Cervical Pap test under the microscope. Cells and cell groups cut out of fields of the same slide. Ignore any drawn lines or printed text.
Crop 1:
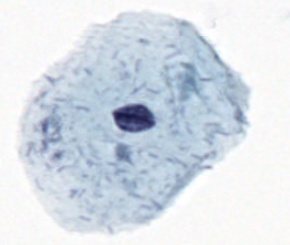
Finding: intermediate squamous cell(s)
Category: normal cellular component
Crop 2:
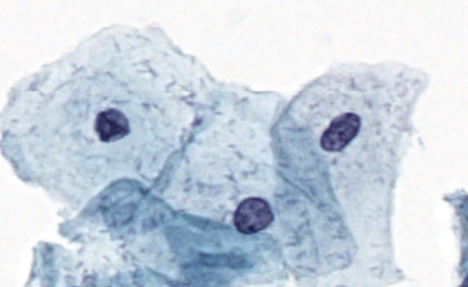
Finding: intermediate squamous cell(s)
Category: normal cellular component
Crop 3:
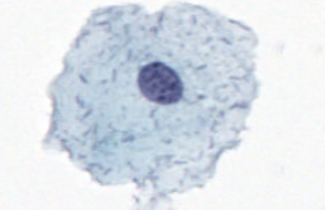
Finding: intermediate squamous cell(s)
Category: normal cellular component
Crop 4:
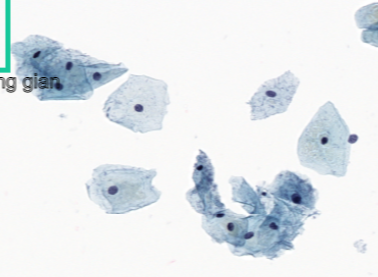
Finding: intermediate squamous cell(s)
Category: normal cellular component
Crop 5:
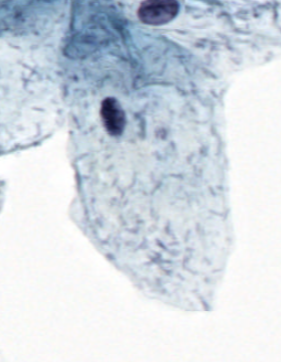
Finding: intermediate squamous cell(s)
Category: normal cellular component
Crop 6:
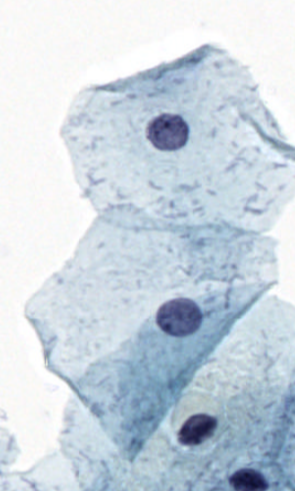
Finding: intermediate squamous cell(s)
Category: normal cellular component
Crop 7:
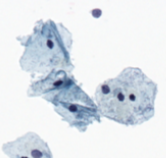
Finding: intermediate squamous cell(s)
Category: normal cellular component
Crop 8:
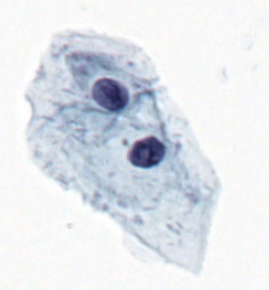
Finding: intermediate squamous cell(s)
Category: normal cellular component